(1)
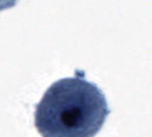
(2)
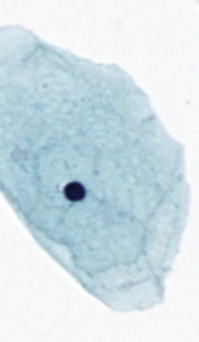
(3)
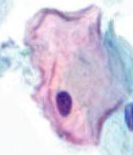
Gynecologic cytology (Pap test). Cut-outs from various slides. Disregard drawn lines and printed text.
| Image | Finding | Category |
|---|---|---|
| 1 | parabasal cell(s) | normal cellular component |
| 2 | superficial squamous cell(s) | normal cellular component |
| 3 | superficial squamous cell(s) | normal cellular component |